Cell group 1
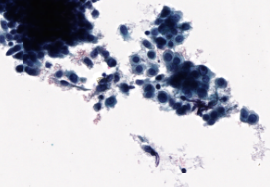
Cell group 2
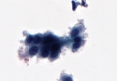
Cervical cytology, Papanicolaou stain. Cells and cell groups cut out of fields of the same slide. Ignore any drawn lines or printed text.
{"cell_group_1": "ASC-H", "cell_group_2": "endocervical cell(s)"}